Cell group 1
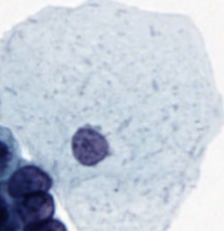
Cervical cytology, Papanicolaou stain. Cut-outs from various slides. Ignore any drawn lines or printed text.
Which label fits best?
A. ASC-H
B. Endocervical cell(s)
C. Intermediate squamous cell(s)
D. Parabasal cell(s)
C. Intermediate squamous cell(s)
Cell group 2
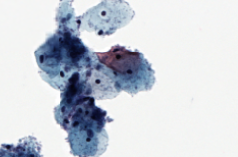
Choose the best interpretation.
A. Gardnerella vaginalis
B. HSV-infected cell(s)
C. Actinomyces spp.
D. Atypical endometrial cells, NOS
A. Gardnerella vaginalis